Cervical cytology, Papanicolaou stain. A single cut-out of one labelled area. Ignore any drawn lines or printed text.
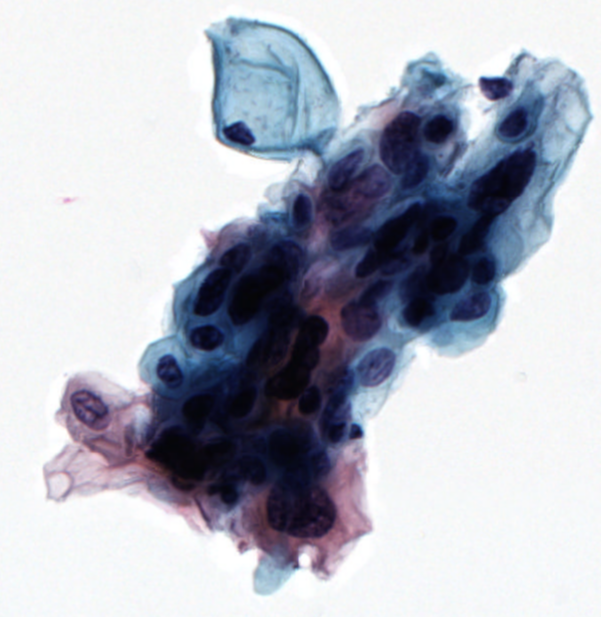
Low-grade squamous intraepithelial lesion (LSIL). Category: epithelial cell abnormality, squamous.